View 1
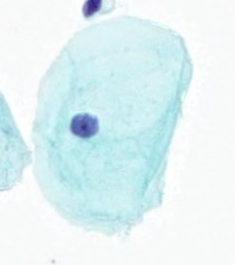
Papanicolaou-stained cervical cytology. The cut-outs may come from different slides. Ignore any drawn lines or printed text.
Finding: intermediate squamous cell(s)
Category: normal cellular component
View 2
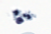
Finding: polymorphonuclear neutrophil(s)